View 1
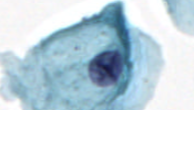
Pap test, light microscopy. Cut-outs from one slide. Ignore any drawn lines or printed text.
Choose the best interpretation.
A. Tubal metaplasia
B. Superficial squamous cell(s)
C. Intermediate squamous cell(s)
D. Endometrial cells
C. Intermediate squamous cell(s)
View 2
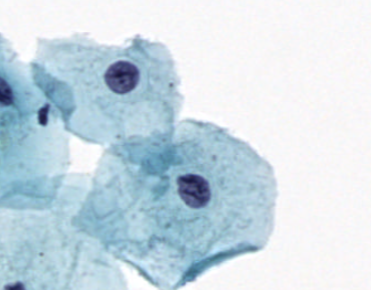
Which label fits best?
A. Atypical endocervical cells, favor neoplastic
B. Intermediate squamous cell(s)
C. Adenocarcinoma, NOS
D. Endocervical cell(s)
B. Intermediate squamous cell(s)